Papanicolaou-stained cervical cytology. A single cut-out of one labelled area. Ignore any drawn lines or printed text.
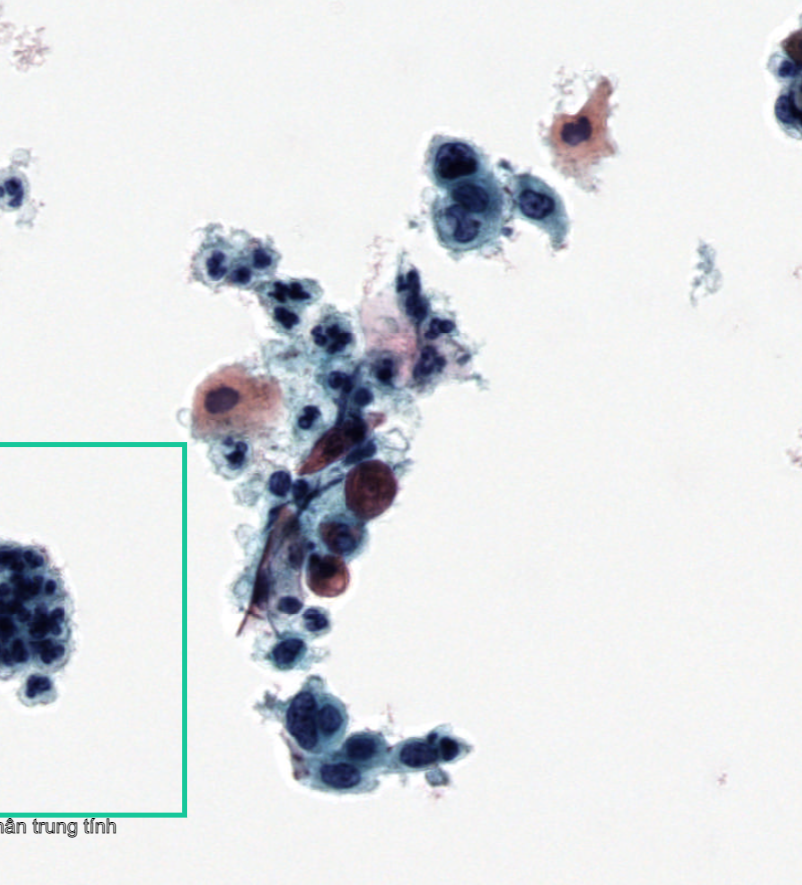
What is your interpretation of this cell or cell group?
Squamous cell carcinoma (SCC).